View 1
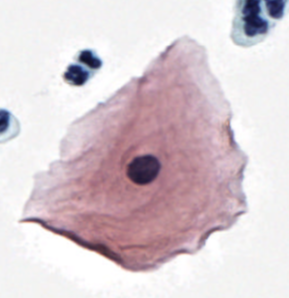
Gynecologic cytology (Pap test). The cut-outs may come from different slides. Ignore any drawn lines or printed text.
Read as superficial squamous cell(s).
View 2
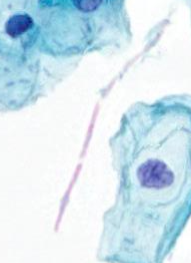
Read as Candida spp.
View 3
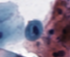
Read as squamous metaplasia.
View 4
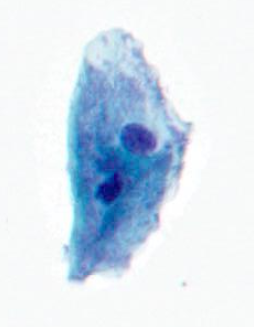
Interpretation: Gardnerella vaginalis (shift in flora suggestive of bacterial vaginosis).
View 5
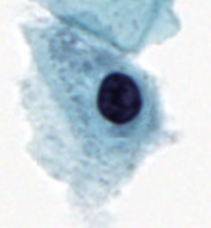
This shows atypical squamous cells of undetermined significance (ASC-US).